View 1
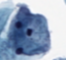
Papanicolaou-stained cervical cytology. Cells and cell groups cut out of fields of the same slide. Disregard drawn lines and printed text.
Seen here: Gardnerella vaginalis (category: organism).
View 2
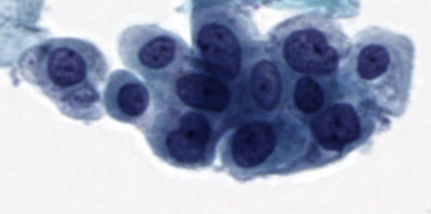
Seen here: basal cell(s) (category: normal cellular component).
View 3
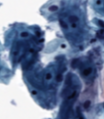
Read as Gardnerella vaginalis.
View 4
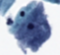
Gardnerella vaginalis.
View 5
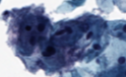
Read as Gardnerella vaginalis.
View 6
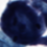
Gardnerella vaginalis. Category: organism.
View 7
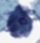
Seen here: Gardnerella vaginalis (category: organism).
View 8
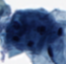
The finding here is Gardnerella vaginalis.